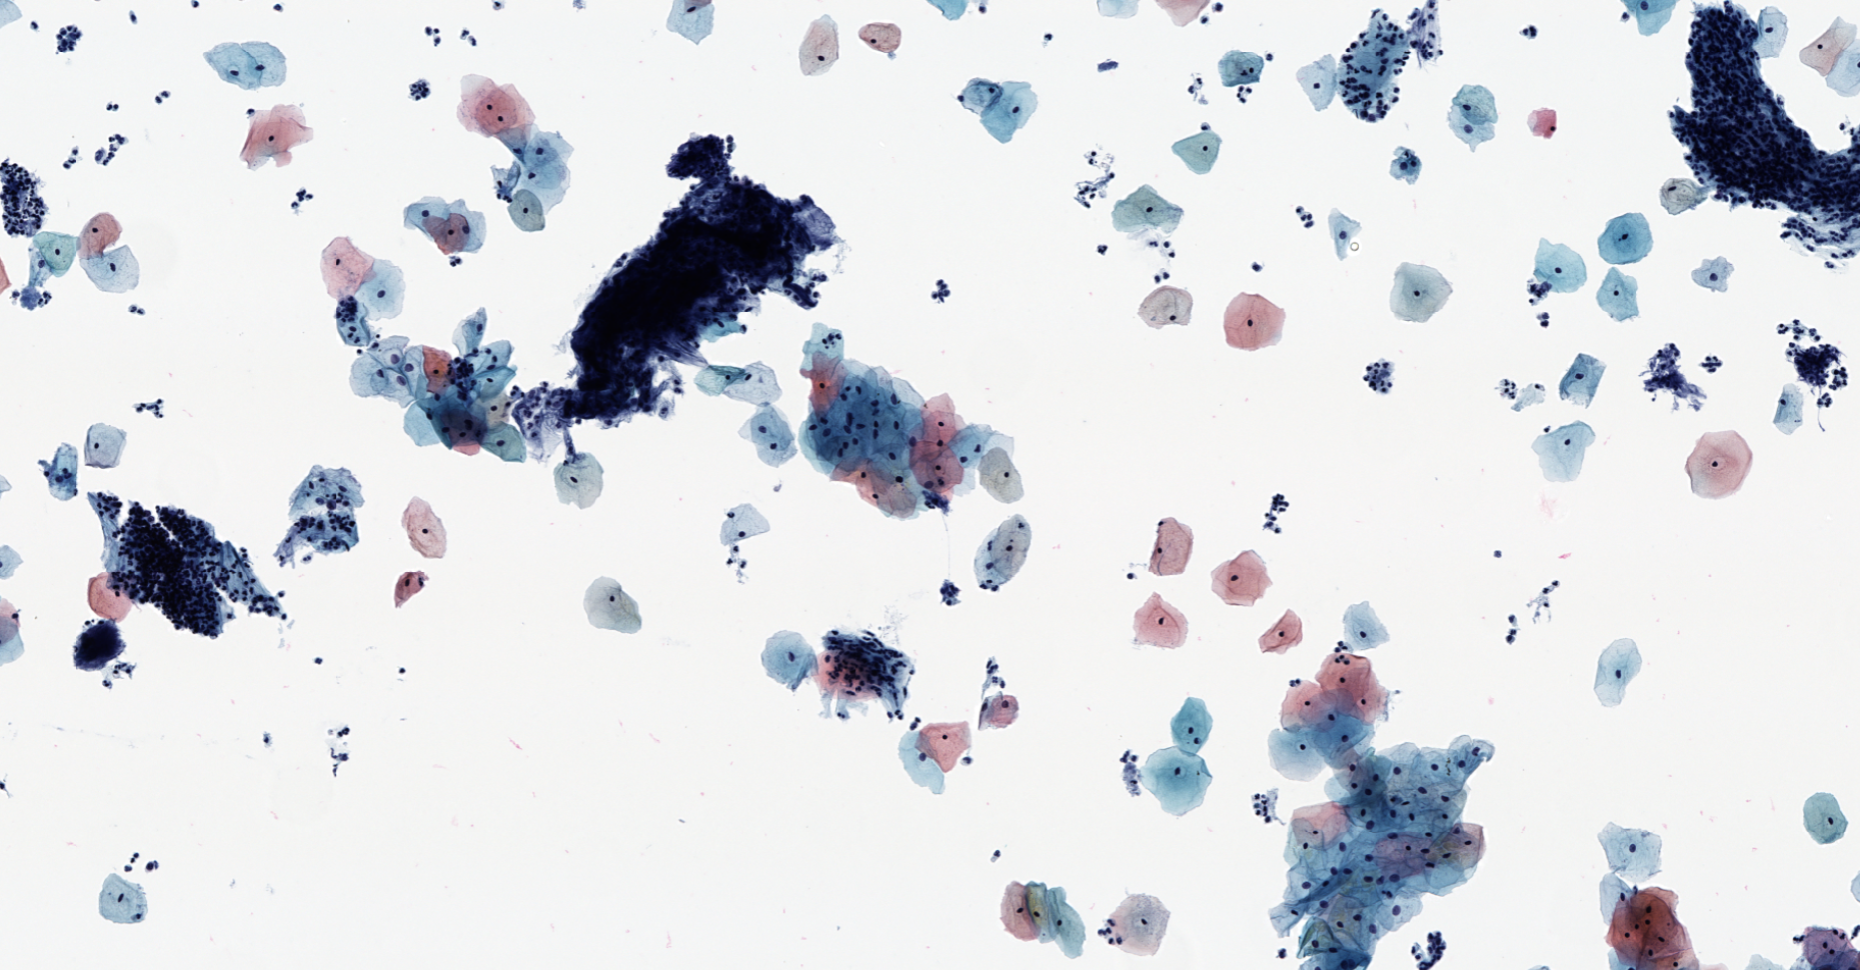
Cervical Pap test under the microscope.
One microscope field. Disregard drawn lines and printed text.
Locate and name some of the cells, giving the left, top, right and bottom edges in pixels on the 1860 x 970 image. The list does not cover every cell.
1. ASC-US: left=342, top=337, right=442, bottom=405
2. Superficial squamous cell(s): left=1580, top=201, right=1673, bottom=290